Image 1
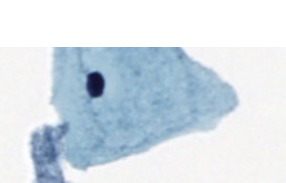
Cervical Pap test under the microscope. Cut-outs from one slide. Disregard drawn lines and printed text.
Read as intermediate squamous cell(s).
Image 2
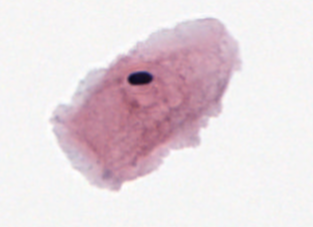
Read as superficial squamous cell(s).